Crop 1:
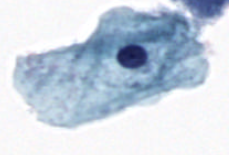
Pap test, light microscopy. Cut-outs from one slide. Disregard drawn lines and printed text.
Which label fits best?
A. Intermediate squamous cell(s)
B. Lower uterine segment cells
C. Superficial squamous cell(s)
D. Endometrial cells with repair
A. Intermediate squamous cell(s)
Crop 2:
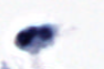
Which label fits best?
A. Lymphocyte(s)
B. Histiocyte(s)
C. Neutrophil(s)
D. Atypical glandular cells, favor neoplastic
C. Neutrophil(s)